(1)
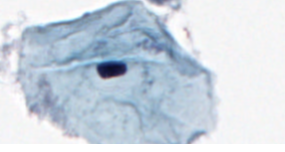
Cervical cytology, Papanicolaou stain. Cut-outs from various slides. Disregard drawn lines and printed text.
This shows superficial squamous cell(s).
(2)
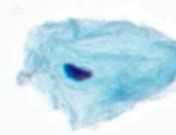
Superficial squamous cell(s). Category: normal cellular component.
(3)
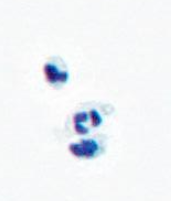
Interpretation: neutrophil(s).
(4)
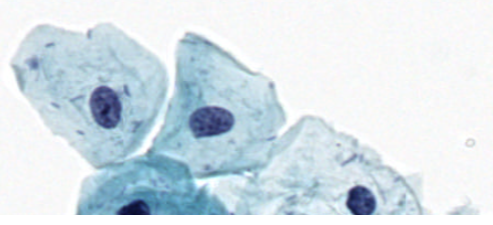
Intermediate squamous cell(s). Category: normal cellular component.
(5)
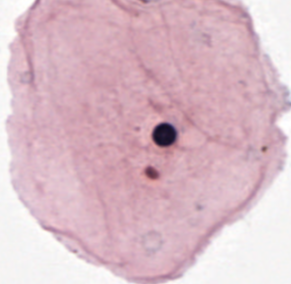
The finding here is superficial squamous cell(s).
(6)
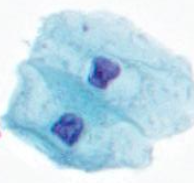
Read as superficial squamous cell(s).
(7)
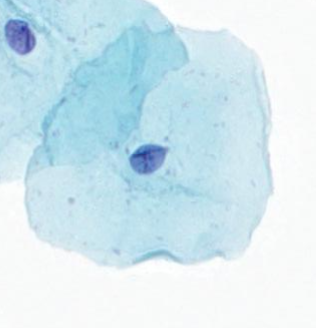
This shows intermediate squamous cell(s).
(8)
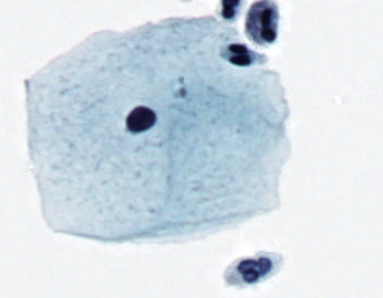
This shows superficial squamous cell(s).